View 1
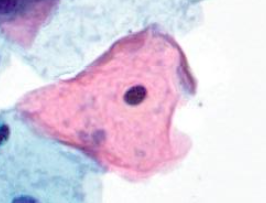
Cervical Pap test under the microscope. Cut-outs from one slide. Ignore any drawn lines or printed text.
{"finding": "superficial squamous cell(s)", "category": "normal cellular component"}
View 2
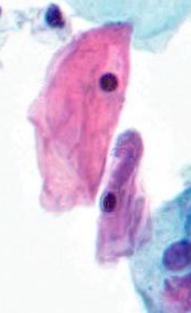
{"finding": "superficial squamous cell(s)", "category": "normal cellular component"}
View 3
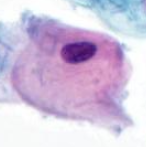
{"finding": "superficial squamous cell(s)", "category": "normal cellular component"}
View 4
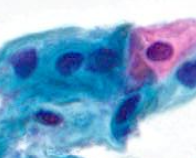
{"finding": "superficial squamous cell(s)", "category": "normal cellular component"}
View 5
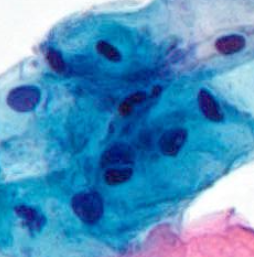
{"finding": "intermediate squamous cell(s)", "category": "normal cellular component"}
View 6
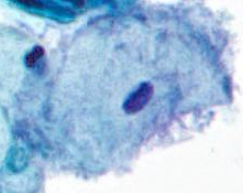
{"finding": "superficial squamous cell(s)", "category": "normal cellular component"}